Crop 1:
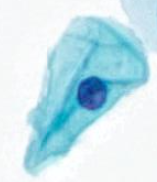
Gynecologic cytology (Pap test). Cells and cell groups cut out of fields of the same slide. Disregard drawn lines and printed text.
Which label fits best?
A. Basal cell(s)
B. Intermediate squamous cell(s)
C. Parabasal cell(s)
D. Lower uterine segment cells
B. Intermediate squamous cell(s)
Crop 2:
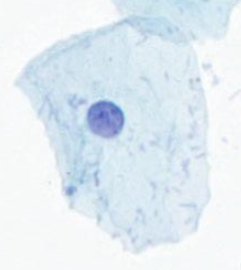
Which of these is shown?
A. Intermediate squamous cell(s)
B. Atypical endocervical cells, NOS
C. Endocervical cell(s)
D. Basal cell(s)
A. Intermediate squamous cell(s)
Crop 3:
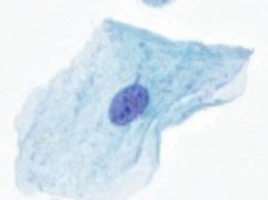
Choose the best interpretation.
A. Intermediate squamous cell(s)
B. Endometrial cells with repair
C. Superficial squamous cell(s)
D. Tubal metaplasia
A. Intermediate squamous cell(s)